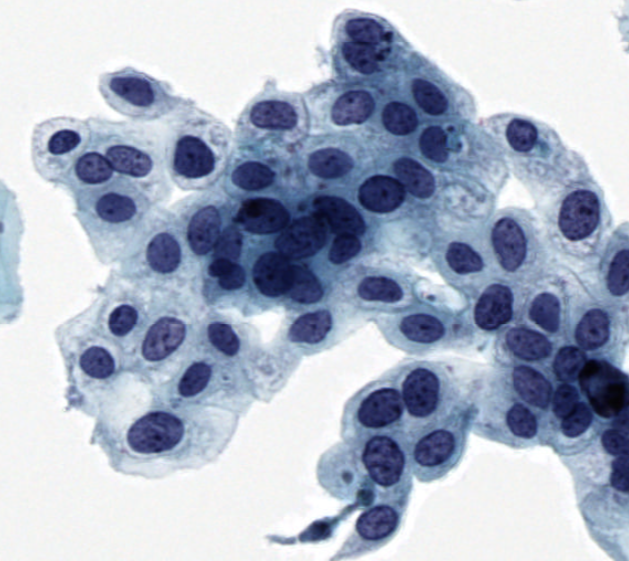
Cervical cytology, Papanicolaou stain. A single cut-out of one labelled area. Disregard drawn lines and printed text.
{"finding": "HSIL", "category": "epithelial cell abnormality, squamous"}